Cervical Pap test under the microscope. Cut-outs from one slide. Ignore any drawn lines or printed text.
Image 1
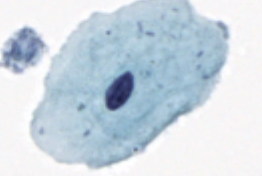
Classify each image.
Interpretation: intermediate squamous cell(s).
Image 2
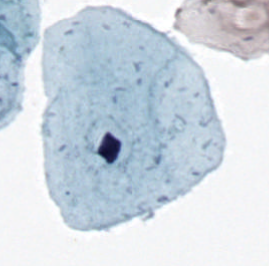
This shows superficial squamous cell(s).
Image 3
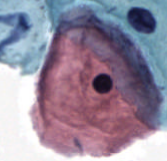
Superficial squamous cell(s). Category: normal cellular component.
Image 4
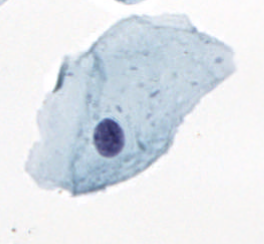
This shows intermediate squamous cell(s).
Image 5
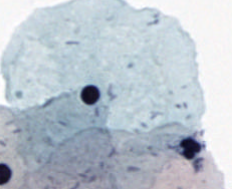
The finding here is superficial squamous cell(s).
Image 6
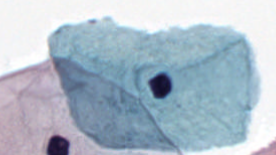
Seen here: superficial squamous cell(s) (category: normal cellular component).
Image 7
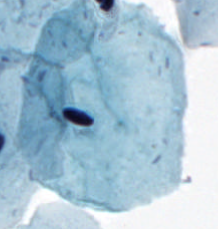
Interpretation: superficial squamous cell(s).
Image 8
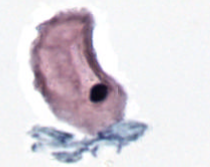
The finding here is superficial squamous cell(s).